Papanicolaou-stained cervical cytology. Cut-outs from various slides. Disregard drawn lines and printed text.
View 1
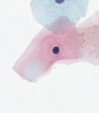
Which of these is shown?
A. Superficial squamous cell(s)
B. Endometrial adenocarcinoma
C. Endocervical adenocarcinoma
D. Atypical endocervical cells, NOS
A. Superficial squamous cell(s)
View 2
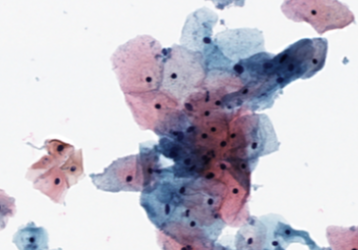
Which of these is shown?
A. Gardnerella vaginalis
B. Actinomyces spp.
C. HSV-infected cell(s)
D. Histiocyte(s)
A. Gardnerella vaginalis
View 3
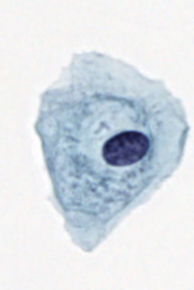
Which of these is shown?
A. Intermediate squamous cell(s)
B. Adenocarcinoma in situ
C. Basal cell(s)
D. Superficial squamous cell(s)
A. Intermediate squamous cell(s)